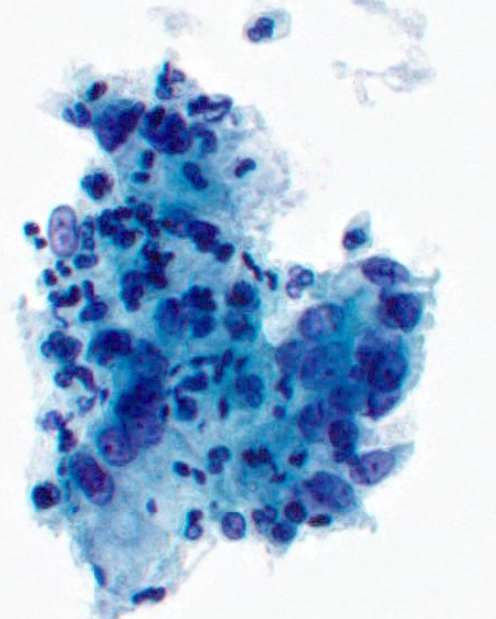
Gynecologic cytology (Pap test).
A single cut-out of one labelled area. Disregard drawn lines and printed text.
Endocervical glandular cell(s).